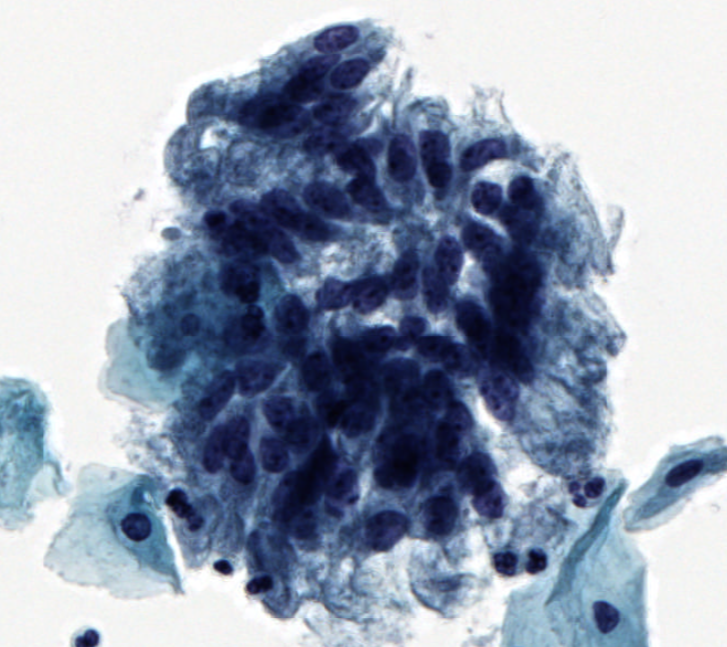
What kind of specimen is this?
Cervical cytology, Papanicolaou stain.
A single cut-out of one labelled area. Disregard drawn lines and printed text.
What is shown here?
Endocervical cell(s).